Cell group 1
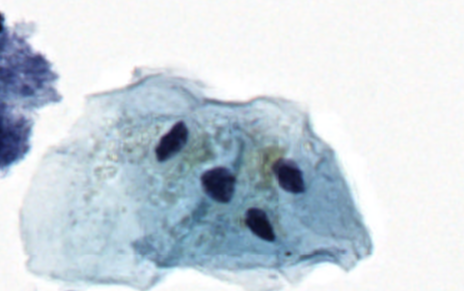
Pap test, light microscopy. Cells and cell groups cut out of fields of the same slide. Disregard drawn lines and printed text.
Finding: intermediate squamous cell(s)
Category: normal cellular component
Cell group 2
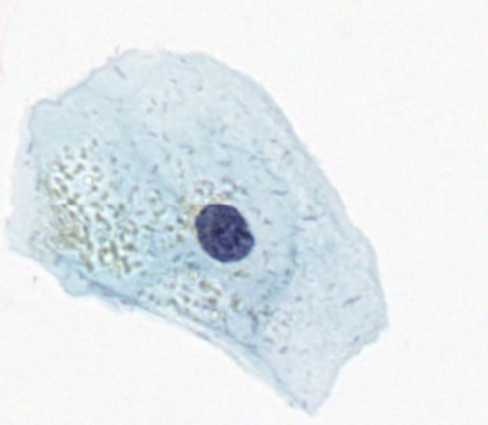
Finding: intermediate squamous cell(s)
Category: normal cellular component
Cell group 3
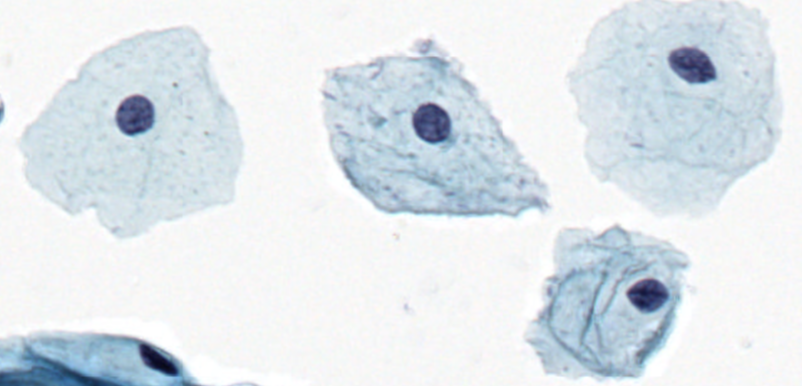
Finding: intermediate squamous cell(s)
Category: normal cellular component
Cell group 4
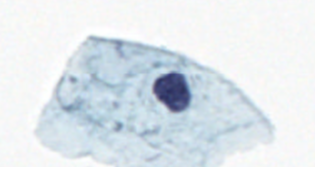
Finding: intermediate squamous cell(s)
Category: normal cellular component